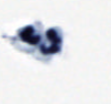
Gynecologic cytology (Pap test).
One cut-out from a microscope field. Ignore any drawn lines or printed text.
The finding here is polymorphonuclear neutrophil(s).